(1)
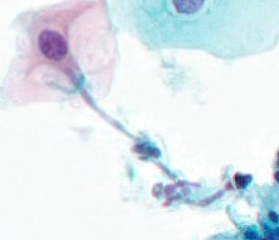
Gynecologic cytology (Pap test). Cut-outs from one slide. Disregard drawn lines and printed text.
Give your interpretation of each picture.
The finding here is Candida spp.
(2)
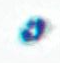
The finding here is polymorphonuclear neutrophil(s).
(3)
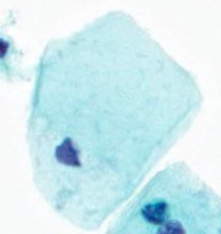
Intermediate squamous cell(s).
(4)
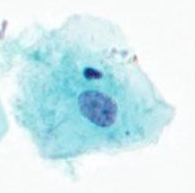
Intermediate squamous cell(s). Category: normal cellular component.